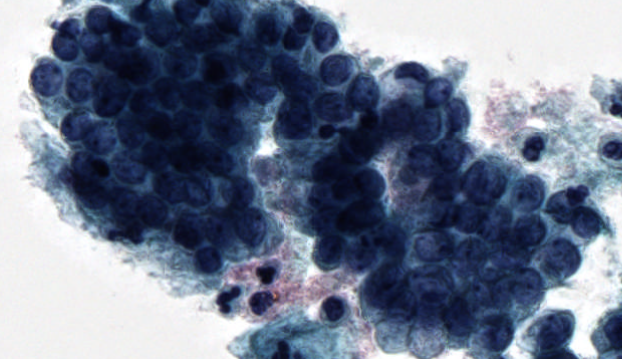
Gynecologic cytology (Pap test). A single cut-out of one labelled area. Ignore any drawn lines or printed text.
This shows endocervical glandular cell(s).